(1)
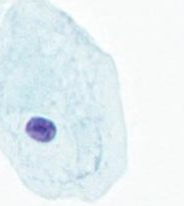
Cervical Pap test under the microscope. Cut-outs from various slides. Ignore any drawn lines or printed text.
{"finding": "intermediate squamous cell(s)", "category": "normal cellular component"}
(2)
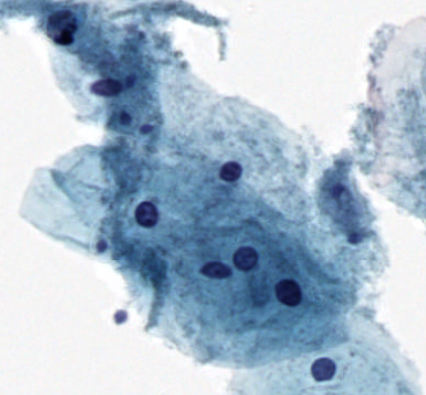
{"finding": "Gardnerella vaginalis", "category": "organism"}
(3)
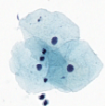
{"finding": "intermediate squamous cell(s)", "category": "normal cellular component"}
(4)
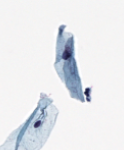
{"finding": "intermediate squamous cell(s)", "category": "normal cellular component"}